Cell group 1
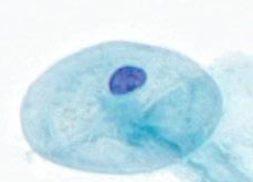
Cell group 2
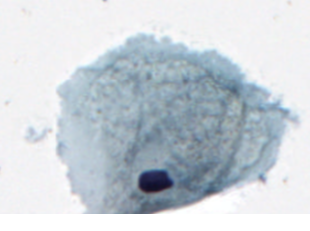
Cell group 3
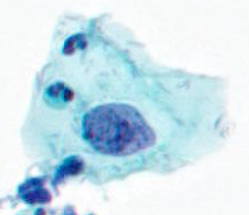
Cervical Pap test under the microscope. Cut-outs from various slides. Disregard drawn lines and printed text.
{"cell_group_1": "intermediate squamous cell(s)", "cell_group_2": "superficial squamous cell(s)", "cell_group_3": "LSIL"}